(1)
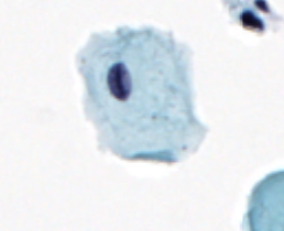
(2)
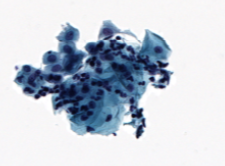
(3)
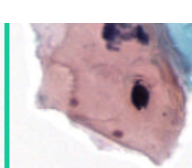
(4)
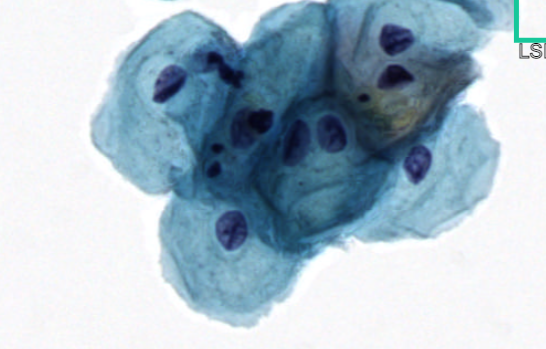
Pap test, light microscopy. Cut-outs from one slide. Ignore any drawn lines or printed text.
Image 1: intermediate squamous cell(s)
Image 2: ASC-H
Image 3: superficial squamous cell(s)
Image 4: intermediate squamous cell(s)